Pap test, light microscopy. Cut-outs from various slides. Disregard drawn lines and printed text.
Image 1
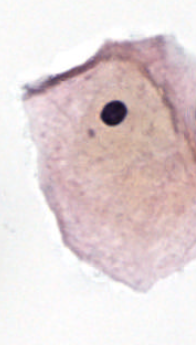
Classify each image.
Seen here: superficial squamous cell(s) (category: normal cellular component).
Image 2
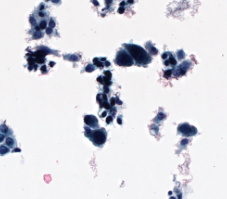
Squamous cell carcinoma. Category: epithelial cell abnormality, squamous.
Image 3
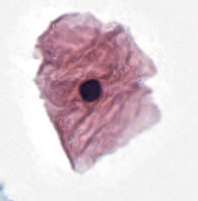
Read as superficial squamous cell(s).
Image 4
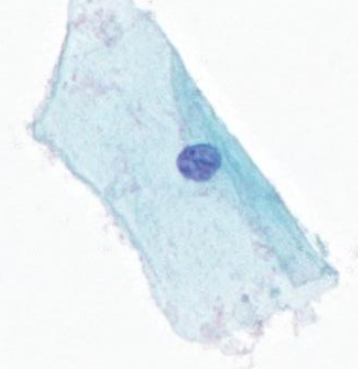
Intermediate squamous cell(s).
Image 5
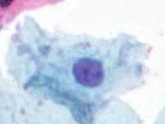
Read as intermediate squamous cell(s).
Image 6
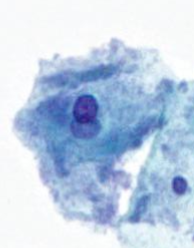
Interpretation: Gardnerella vaginalis (shift in flora suggestive of bacterial vaginosis).
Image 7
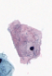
Seen here: superficial squamous cell(s) (category: normal cellular component).
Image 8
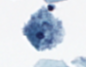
The finding here is Gardnerella vaginalis (shift in flora suggestive of bacterial vaginosis).